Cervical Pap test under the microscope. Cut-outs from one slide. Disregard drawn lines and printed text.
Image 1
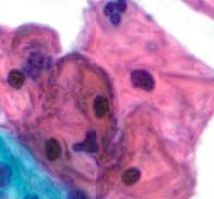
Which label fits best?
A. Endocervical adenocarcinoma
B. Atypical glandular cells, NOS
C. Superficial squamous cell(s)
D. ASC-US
C. Superficial squamous cell(s)
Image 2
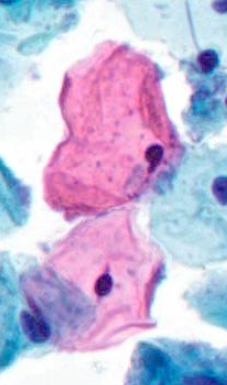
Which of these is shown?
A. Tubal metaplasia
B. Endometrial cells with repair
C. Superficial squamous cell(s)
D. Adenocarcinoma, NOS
C. Superficial squamous cell(s)